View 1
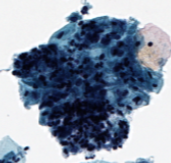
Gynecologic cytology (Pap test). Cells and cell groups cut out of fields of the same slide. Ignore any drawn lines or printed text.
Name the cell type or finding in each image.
Read as polymorphonuclear neutrophil(s).
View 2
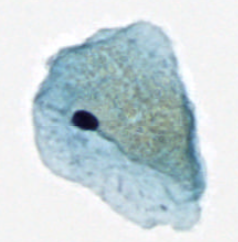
Read as intermediate squamous cell(s).
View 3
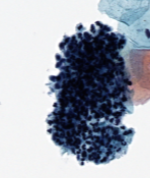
Read as polymorphonuclear neutrophil(s).
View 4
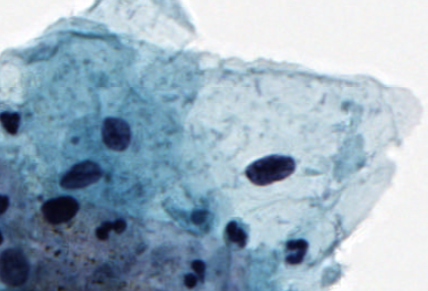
Interpretation: intermediate squamous cell(s).
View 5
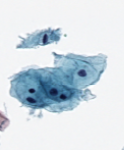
This shows intermediate squamous cell(s).